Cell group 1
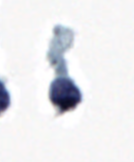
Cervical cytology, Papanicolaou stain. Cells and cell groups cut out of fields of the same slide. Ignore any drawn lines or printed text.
{"finding": "endocervical cell(s)", "category": "normal cellular component"}
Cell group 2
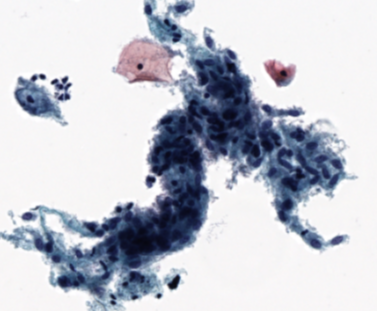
{"finding": "endocervical cell(s)", "category": "normal cellular component"}
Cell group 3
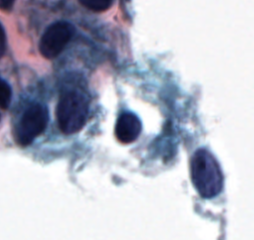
{"finding": "endocervical cell(s)", "category": "normal cellular component"}
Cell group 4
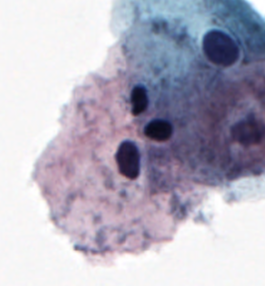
{"finding": "superficial squamous cell(s)", "category": "normal cellular component"}
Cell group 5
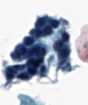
{"finding": "endocervical cell(s)", "category": "normal cellular component"}
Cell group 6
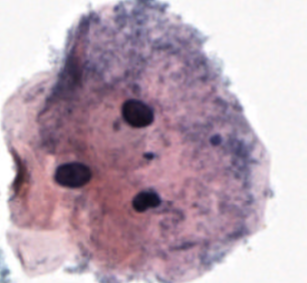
{"finding": "superficial squamous cell(s)", "category": "normal cellular component"}